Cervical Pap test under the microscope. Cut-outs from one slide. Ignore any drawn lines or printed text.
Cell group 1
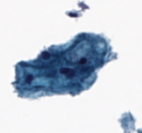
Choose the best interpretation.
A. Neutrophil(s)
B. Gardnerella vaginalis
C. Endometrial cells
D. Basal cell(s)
B. Gardnerella vaginalis
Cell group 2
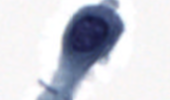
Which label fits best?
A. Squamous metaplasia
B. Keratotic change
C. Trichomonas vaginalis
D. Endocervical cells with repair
A. Squamous metaplasia
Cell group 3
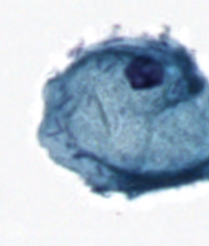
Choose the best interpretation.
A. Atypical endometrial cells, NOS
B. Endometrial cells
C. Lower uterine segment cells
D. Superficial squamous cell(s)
D. Superficial squamous cell(s)